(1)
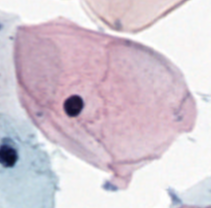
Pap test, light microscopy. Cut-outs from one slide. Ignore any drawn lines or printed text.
{"finding": "superficial squamous cell(s)", "category": "normal cellular component"}
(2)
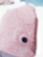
{"finding": "superficial squamous cell(s)", "category": "normal cellular component"}
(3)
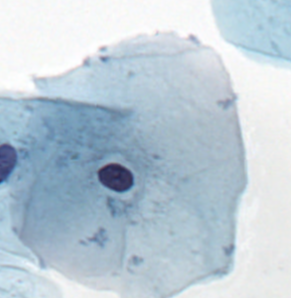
{"finding": "intermediate squamous cell(s)", "category": "normal cellular component"}
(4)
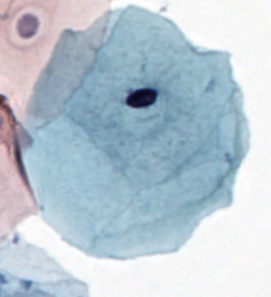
{"finding": "intermediate squamous cell(s)", "category": "normal cellular component"}
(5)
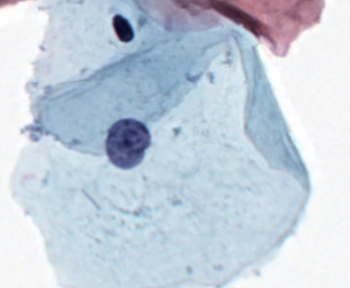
{"finding": "intermediate squamous cell(s)", "category": "normal cellular component"}
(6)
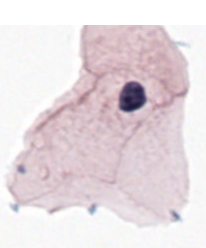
{"finding": "superficial squamous cell(s)", "category": "normal cellular component"}
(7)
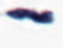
{"finding": "neutrophil(s)"}
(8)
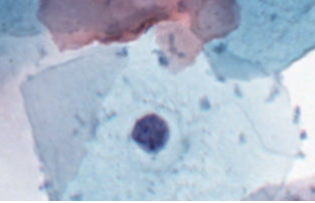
{"finding": "intermediate squamous cell(s)", "category": "normal cellular component"}